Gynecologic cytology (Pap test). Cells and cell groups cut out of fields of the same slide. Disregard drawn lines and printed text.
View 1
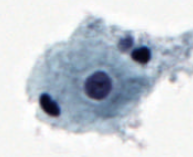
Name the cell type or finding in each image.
The finding here is squamous cell(s) with repair.
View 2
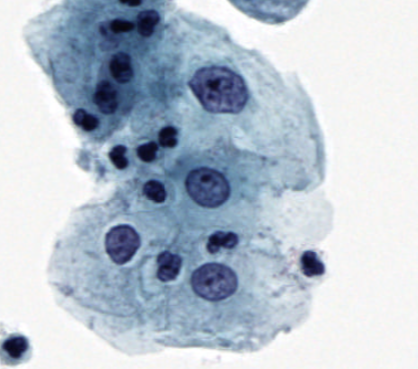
The finding here is squamous cell(s) with repair.
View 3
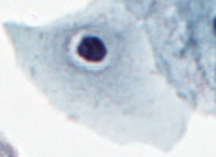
Interpretation: squamous cell(s) with a perinuclear halo.
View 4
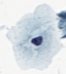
This shows intermediate squamous cell(s).